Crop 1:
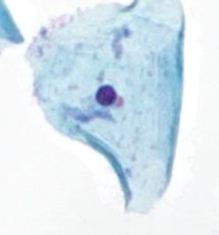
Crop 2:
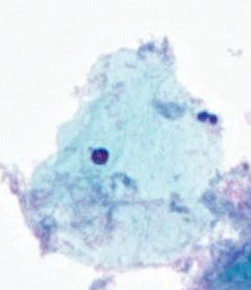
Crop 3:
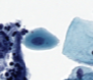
Cervical Pap test under the microscope.
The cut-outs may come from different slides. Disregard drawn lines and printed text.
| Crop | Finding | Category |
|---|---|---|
| 1 | superficial squamous cell(s) | normal cellular component |
| 2 | superficial squamous cell(s) | normal cellular component |
| 3 | squamous metaplasia | non-neoplastic finding |